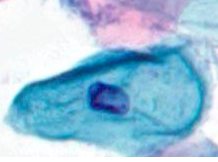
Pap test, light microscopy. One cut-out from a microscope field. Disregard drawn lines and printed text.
Read as atypical squamous cells of undetermined significance (ASC-US).